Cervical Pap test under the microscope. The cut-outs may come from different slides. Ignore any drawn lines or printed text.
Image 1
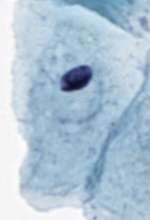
The finding here is intermediate squamous cell(s).
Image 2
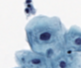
Intermediate squamous cell(s). Category: normal cellular component.
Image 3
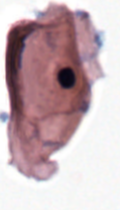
Superficial squamous cell(s).
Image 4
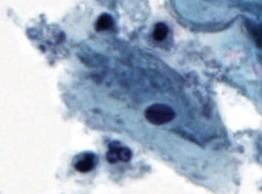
The finding here is intermediate squamous cell(s).
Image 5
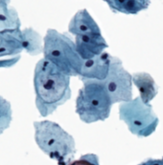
Read as intermediate squamous cell(s).
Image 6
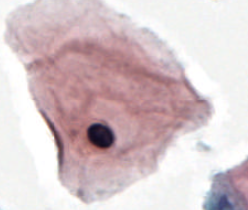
Superficial squamous cell(s).
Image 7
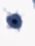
Seen here: squamous metaplasia (category: non-neoplastic finding).
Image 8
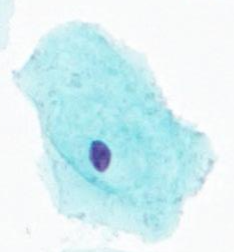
This shows intermediate squamous cell(s).